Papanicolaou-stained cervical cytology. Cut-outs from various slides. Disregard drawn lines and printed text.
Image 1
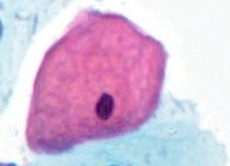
This shows superficial squamous cell(s).
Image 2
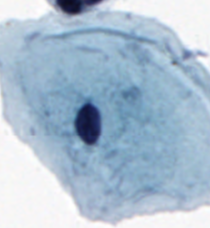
The finding here is superficial squamous cell(s).
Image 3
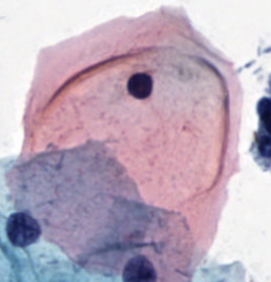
Superficial squamous cell(s).